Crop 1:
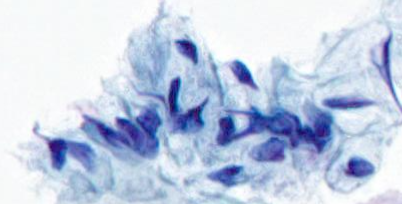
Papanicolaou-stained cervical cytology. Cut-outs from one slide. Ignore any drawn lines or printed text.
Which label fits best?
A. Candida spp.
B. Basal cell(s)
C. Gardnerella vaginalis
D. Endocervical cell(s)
D. Endocervical cell(s)
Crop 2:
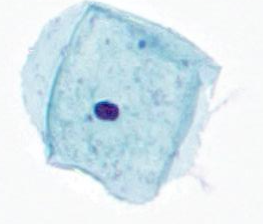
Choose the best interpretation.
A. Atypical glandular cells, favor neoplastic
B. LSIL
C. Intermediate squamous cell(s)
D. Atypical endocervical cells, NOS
C. Intermediate squamous cell(s)